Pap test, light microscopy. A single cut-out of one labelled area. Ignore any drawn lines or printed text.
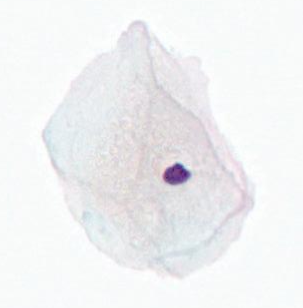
Seen here: superficial squamous cell(s) (category: normal cellular component).